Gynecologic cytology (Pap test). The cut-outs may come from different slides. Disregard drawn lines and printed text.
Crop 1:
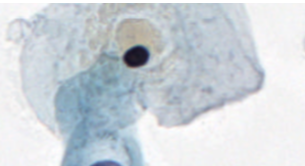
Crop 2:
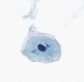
Crop 1: superficial squamous cell(s)
Crop 2: intermediate squamous cell(s)